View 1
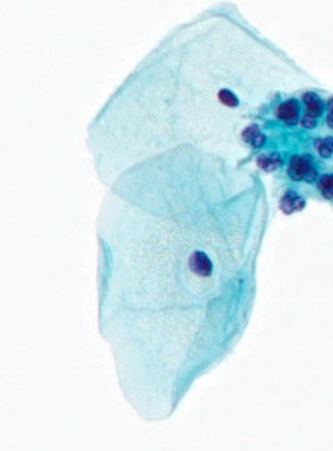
Gynecologic cytology (Pap test).
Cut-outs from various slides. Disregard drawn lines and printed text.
Interpretation: intermediate squamous cell(s).
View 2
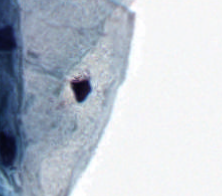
This shows superficial squamous cell(s).
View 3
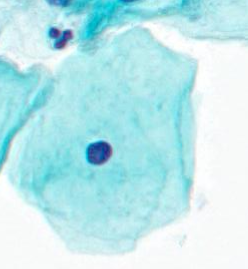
The finding here is superficial squamous cell(s).
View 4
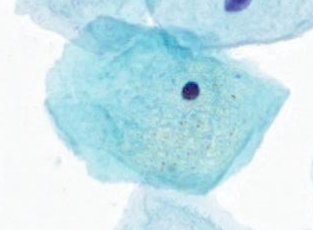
Superficial squamous cell(s).
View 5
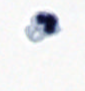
Polymorphonuclear neutrophil(s).